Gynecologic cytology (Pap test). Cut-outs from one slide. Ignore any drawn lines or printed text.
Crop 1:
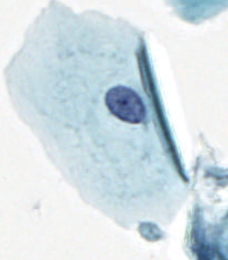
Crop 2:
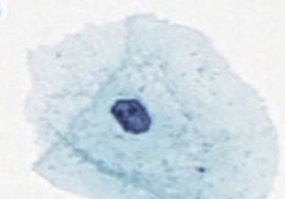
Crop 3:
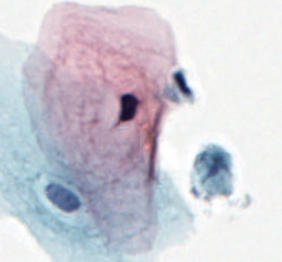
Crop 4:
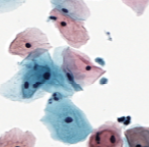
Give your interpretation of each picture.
Crop 1: intermediate squamous cell(s)
Crop 2: intermediate squamous cell(s)
Crop 3: superficial squamous cell(s)
Crop 4: superficial squamous cell(s)